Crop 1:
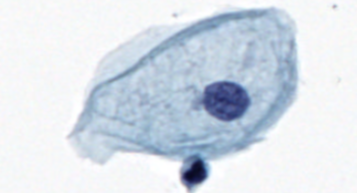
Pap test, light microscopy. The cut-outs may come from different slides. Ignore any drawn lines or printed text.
Finding: intermediate squamous cell(s)
Category: normal cellular component
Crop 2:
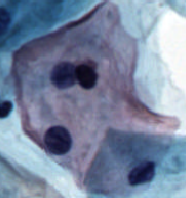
Finding: keratotic change
Category: non-neoplastic finding
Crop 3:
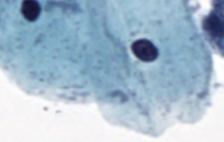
Finding: superficial squamous cell(s)
Category: normal cellular component
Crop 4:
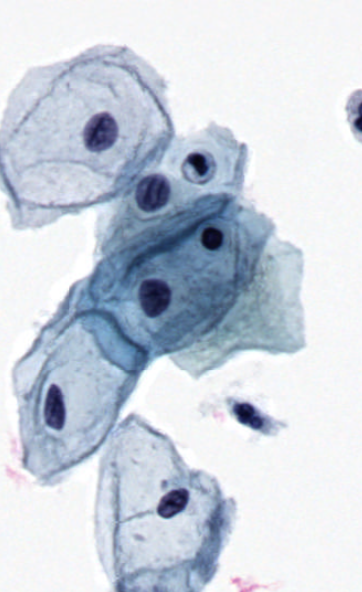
Finding: intermediate squamous cell(s)
Category: normal cellular component
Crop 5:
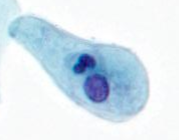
Finding: squamous metaplasia
Category: non-neoplastic finding
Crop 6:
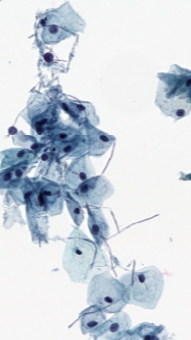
Finding: fungal organisms morphologically consistent with Candida spp.
Category: organism
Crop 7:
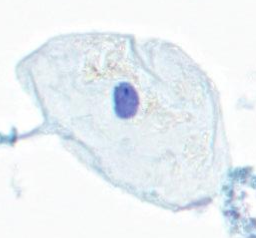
Finding: intermediate squamous cell(s)
Category: normal cellular component
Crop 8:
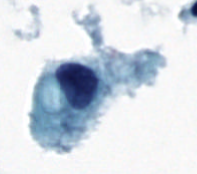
Finding: parabasal cell(s)
Category: normal cellular component